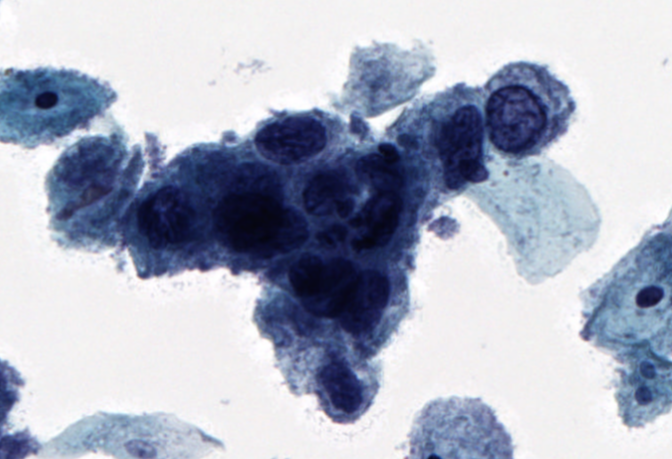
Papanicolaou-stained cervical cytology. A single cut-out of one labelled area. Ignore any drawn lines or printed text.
{"finding": "HSIL", "category": "epithelial cell abnormality, squamous"}